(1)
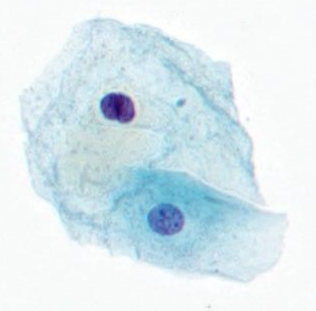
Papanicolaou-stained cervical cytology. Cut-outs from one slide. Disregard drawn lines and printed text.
Intermediate squamous cell(s).
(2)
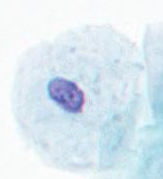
Read as intermediate squamous cell(s).
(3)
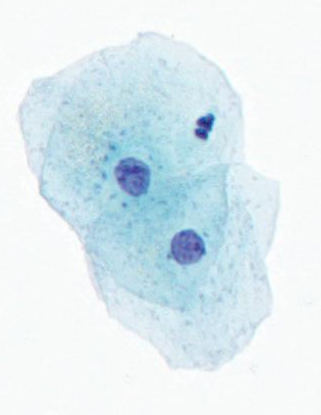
The finding here is intermediate squamous cell(s).
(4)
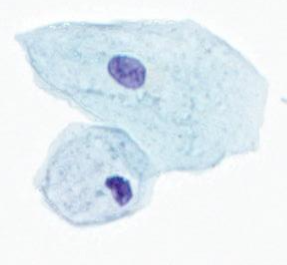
Intermediate squamous cell(s). Category: normal cellular component.
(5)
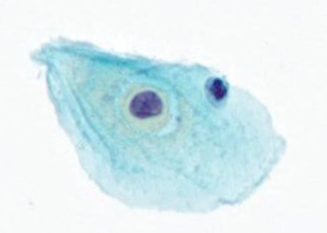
The finding here is intermediate squamous cell(s).
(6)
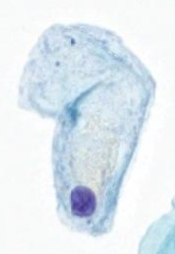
Interpretation: intermediate squamous cell(s).
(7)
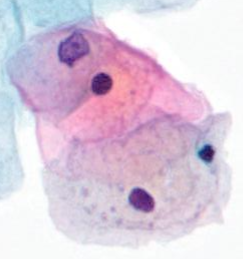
Interpretation: superficial squamous cell(s).
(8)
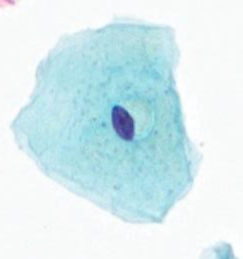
Read as intermediate squamous cell(s).